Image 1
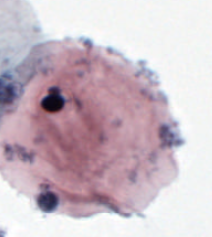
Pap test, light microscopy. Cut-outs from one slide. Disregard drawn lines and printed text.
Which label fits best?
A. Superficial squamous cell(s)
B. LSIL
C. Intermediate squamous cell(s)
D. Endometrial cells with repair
A. Superficial squamous cell(s)
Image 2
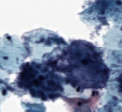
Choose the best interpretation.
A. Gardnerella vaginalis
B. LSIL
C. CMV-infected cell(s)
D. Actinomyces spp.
A. Gardnerella vaginalis
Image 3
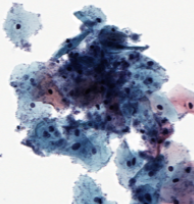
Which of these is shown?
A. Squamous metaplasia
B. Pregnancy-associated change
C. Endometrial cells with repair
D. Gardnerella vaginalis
D. Gardnerella vaginalis